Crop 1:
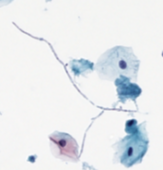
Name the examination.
Papanicolaou-stained cervical cytology.
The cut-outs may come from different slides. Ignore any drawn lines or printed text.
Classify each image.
Read as fungal organisms morphologically consistent with Candida spp.
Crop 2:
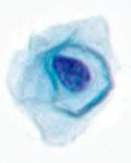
LSIL. Category: epithelial cell abnormality, squamous.
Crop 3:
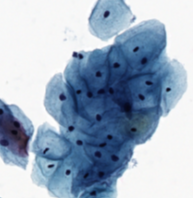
Superficial squamous cell(s).
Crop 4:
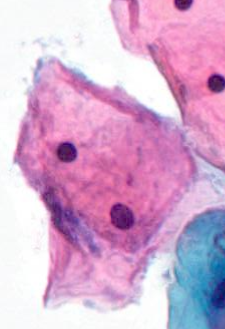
Seen here: superficial squamous cell(s) (category: normal cellular component).
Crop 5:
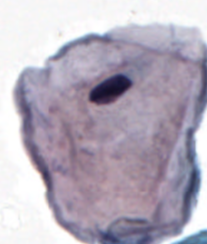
Read as superficial squamous cell(s).
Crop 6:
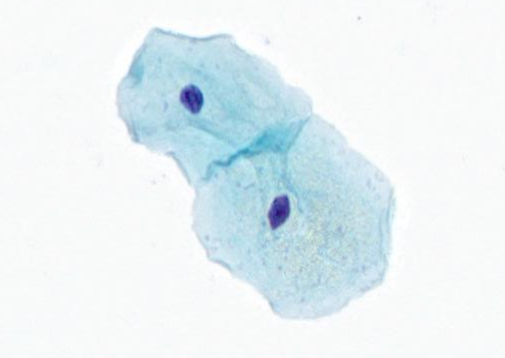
Intermediate squamous cell(s). Category: normal cellular component.
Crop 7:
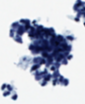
Interpretation: polymorphonuclear neutrophil(s).
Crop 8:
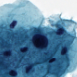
LSIL.